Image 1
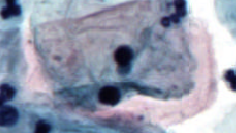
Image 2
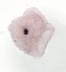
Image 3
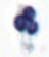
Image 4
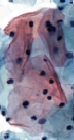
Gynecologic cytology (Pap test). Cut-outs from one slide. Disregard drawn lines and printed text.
Image 1: keratotic change
Image 2: superficial squamous cell(s)
Image 3: neutrophil(s)
Image 4: superficial squamous cell(s)